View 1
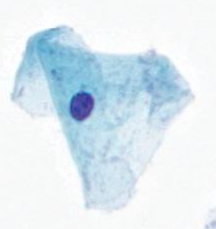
Cervical cytology, Papanicolaou stain.
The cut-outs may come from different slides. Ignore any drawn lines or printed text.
The finding here is intermediate squamous cell(s).
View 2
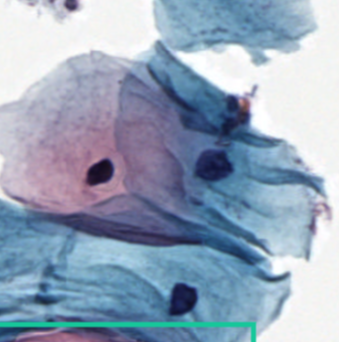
Read as superficial squamous cell(s).
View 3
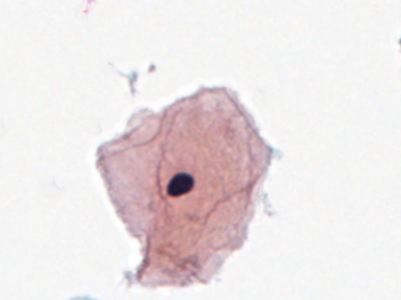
Read as superficial squamous cell(s).